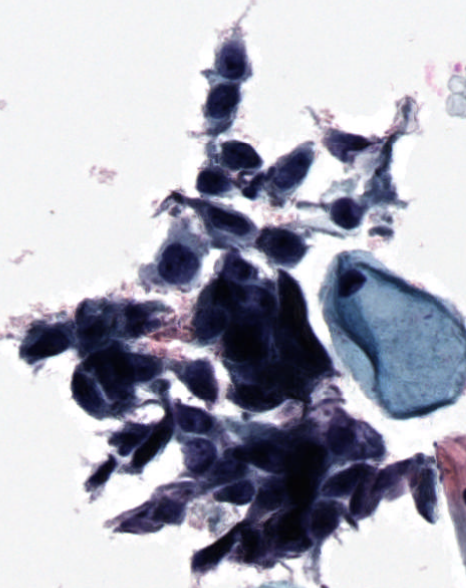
Pap test, light microscopy.
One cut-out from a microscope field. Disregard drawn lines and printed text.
The finding here is atypical glandular cells, favor neoplastic (AGC-FN).